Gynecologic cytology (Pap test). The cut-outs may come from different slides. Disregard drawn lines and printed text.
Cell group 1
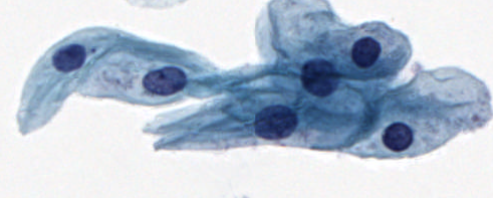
The finding here is squamous metaplasia.
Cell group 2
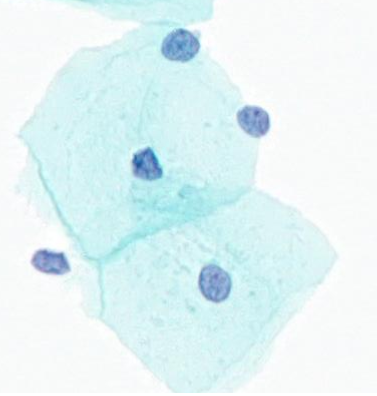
Intermediate squamous cell(s). Category: normal cellular component.
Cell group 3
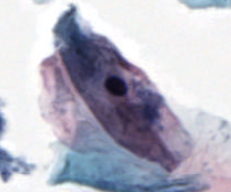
This shows superficial squamous cell(s).
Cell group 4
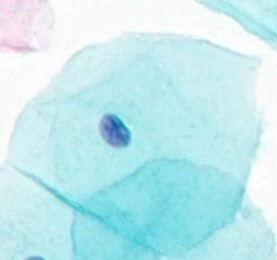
Seen here: intermediate squamous cell(s) (category: normal cellular component).
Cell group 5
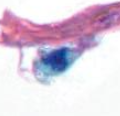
Interpretation: polymorphonuclear neutrophil(s).
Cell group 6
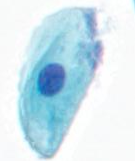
Read as intermediate squamous cell(s).
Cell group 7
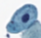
Read as parabasal cell(s).
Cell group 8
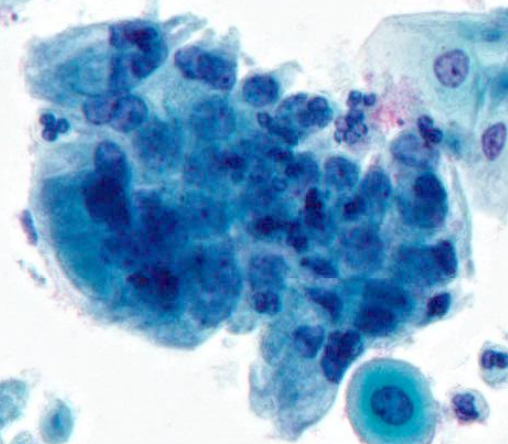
Read as endocervical cells with repair.